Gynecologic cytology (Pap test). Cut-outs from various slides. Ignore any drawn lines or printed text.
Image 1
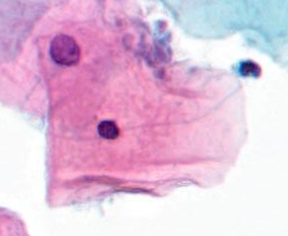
Superficial squamous cell(s).
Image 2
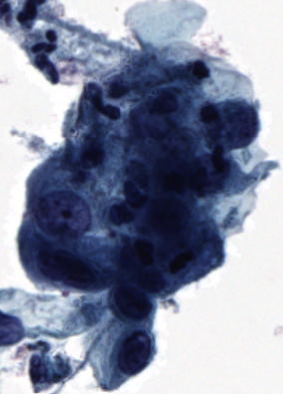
Seen here: ASC-H (category: epithelial cell abnormality, squamous).
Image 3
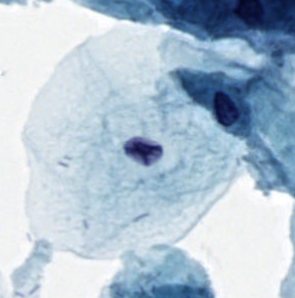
Seen here: intermediate squamous cell(s) (category: normal cellular component).
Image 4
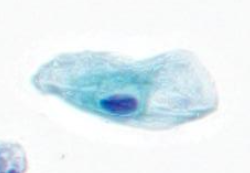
Superficial squamous cell(s). Category: normal cellular component.
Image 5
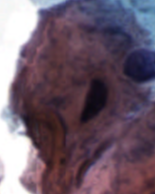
Superficial squamous cell(s). Category: normal cellular component.
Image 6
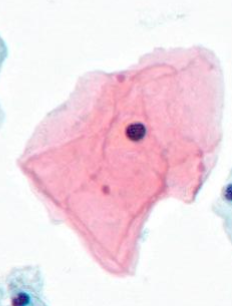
Superficial squamous cell(s). Category: normal cellular component.
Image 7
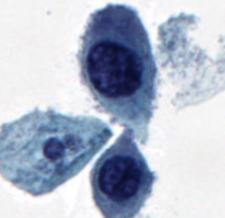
The finding here is ASC-H.
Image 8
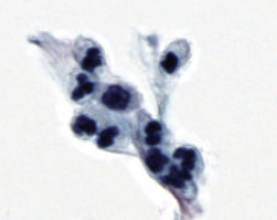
Neutrophil(s).